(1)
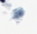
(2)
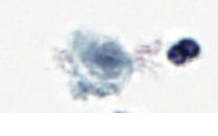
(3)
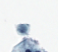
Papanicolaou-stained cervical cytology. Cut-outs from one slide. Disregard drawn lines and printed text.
Image 1: Trichomonas vaginalis
Image 2: Trichomonas vaginalis
Image 3: Trichomonas vaginalis